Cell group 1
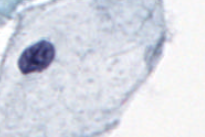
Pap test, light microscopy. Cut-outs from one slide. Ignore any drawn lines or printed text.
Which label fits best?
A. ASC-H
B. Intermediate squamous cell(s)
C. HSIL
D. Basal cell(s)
B. Intermediate squamous cell(s)
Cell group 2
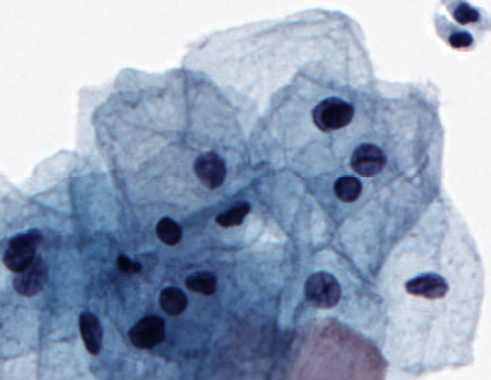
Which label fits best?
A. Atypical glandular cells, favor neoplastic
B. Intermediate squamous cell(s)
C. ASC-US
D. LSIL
B. Intermediate squamous cell(s)
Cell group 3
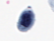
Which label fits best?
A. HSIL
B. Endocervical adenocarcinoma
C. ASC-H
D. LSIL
A. HSIL